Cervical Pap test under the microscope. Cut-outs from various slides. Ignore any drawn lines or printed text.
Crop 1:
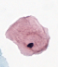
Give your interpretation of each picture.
Seen here: superficial squamous cell(s) (category: normal cellular component).
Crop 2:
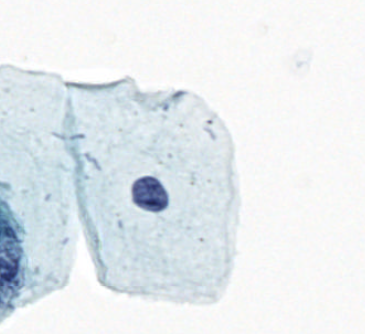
Intermediate squamous cell(s).
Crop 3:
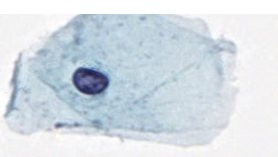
Seen here: intermediate squamous cell(s) (category: normal cellular component).
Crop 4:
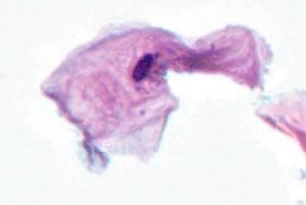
Interpretation: superficial squamous cell(s).
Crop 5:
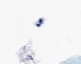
This shows polymorphonuclear neutrophil(s).